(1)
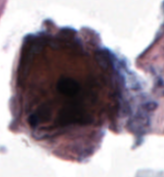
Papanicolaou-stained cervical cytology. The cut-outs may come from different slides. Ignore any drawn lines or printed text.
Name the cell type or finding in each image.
This shows superficial squamous cell(s).
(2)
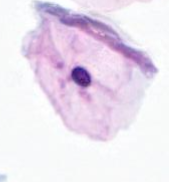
This shows superficial squamous cell(s).
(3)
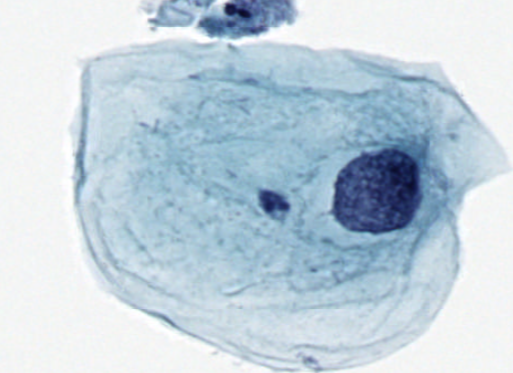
Atypical squamous cells of undetermined significance (ASC-US).
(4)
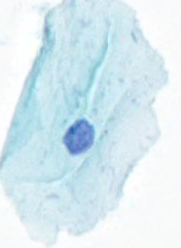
Intermediate squamous cell(s). Category: normal cellular component.
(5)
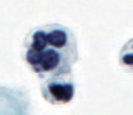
The finding here is neutrophil(s).